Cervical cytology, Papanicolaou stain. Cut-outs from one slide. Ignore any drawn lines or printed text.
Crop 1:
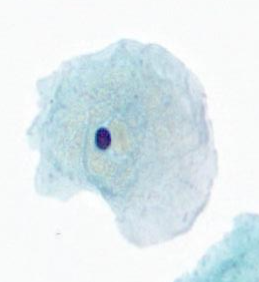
Finding: superficial squamous cell(s)
Category: normal cellular component
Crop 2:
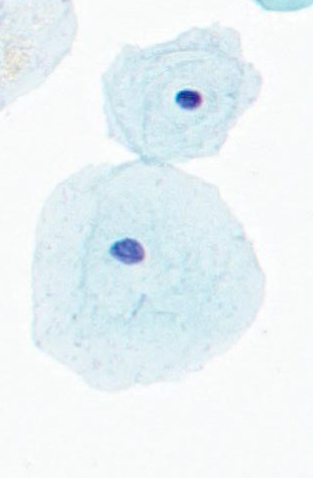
Finding: intermediate squamous cell(s)
Category: normal cellular component
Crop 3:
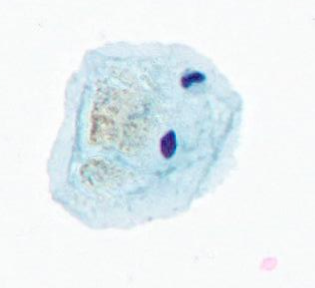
Finding: superficial squamous cell(s)
Category: normal cellular component
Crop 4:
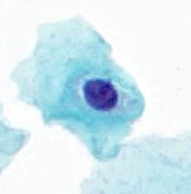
Finding: intermediate squamous cell(s)
Category: normal cellular component
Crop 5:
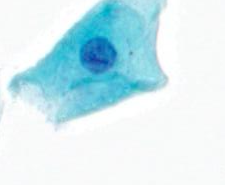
Finding: squamous metaplasia
Category: non-neoplastic finding
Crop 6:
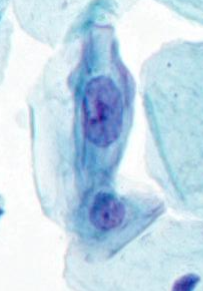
Finding: low-grade squamous intraepithelial lesion (LSIL)
Category: epithelial cell abnormality, squamous